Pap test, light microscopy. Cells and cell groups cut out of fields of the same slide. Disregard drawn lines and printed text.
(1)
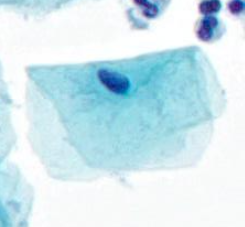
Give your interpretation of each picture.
This shows intermediate squamous cell(s).
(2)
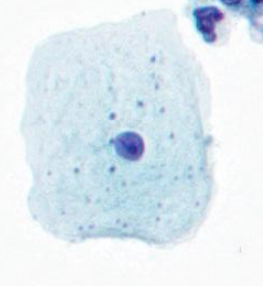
Seen here: intermediate squamous cell(s) (category: normal cellular component).
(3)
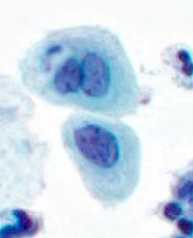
Interpretation: atypical squamous cells, cannot exclude HSIL (ASC-H).
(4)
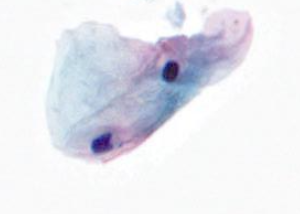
Superficial squamous cell(s). Category: normal cellular component.
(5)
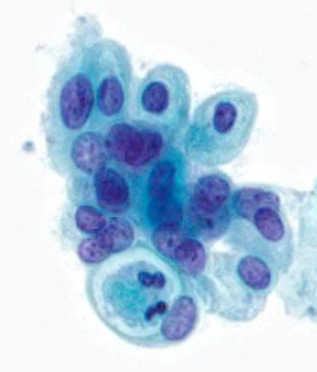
The finding here is atypical squamous cells, cannot exclude HSIL (ASC-H).
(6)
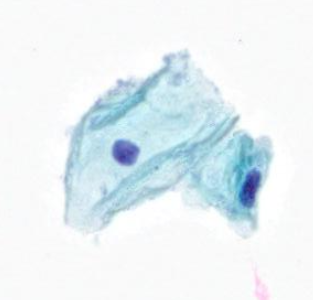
Intermediate squamous cell(s). Category: normal cellular component.